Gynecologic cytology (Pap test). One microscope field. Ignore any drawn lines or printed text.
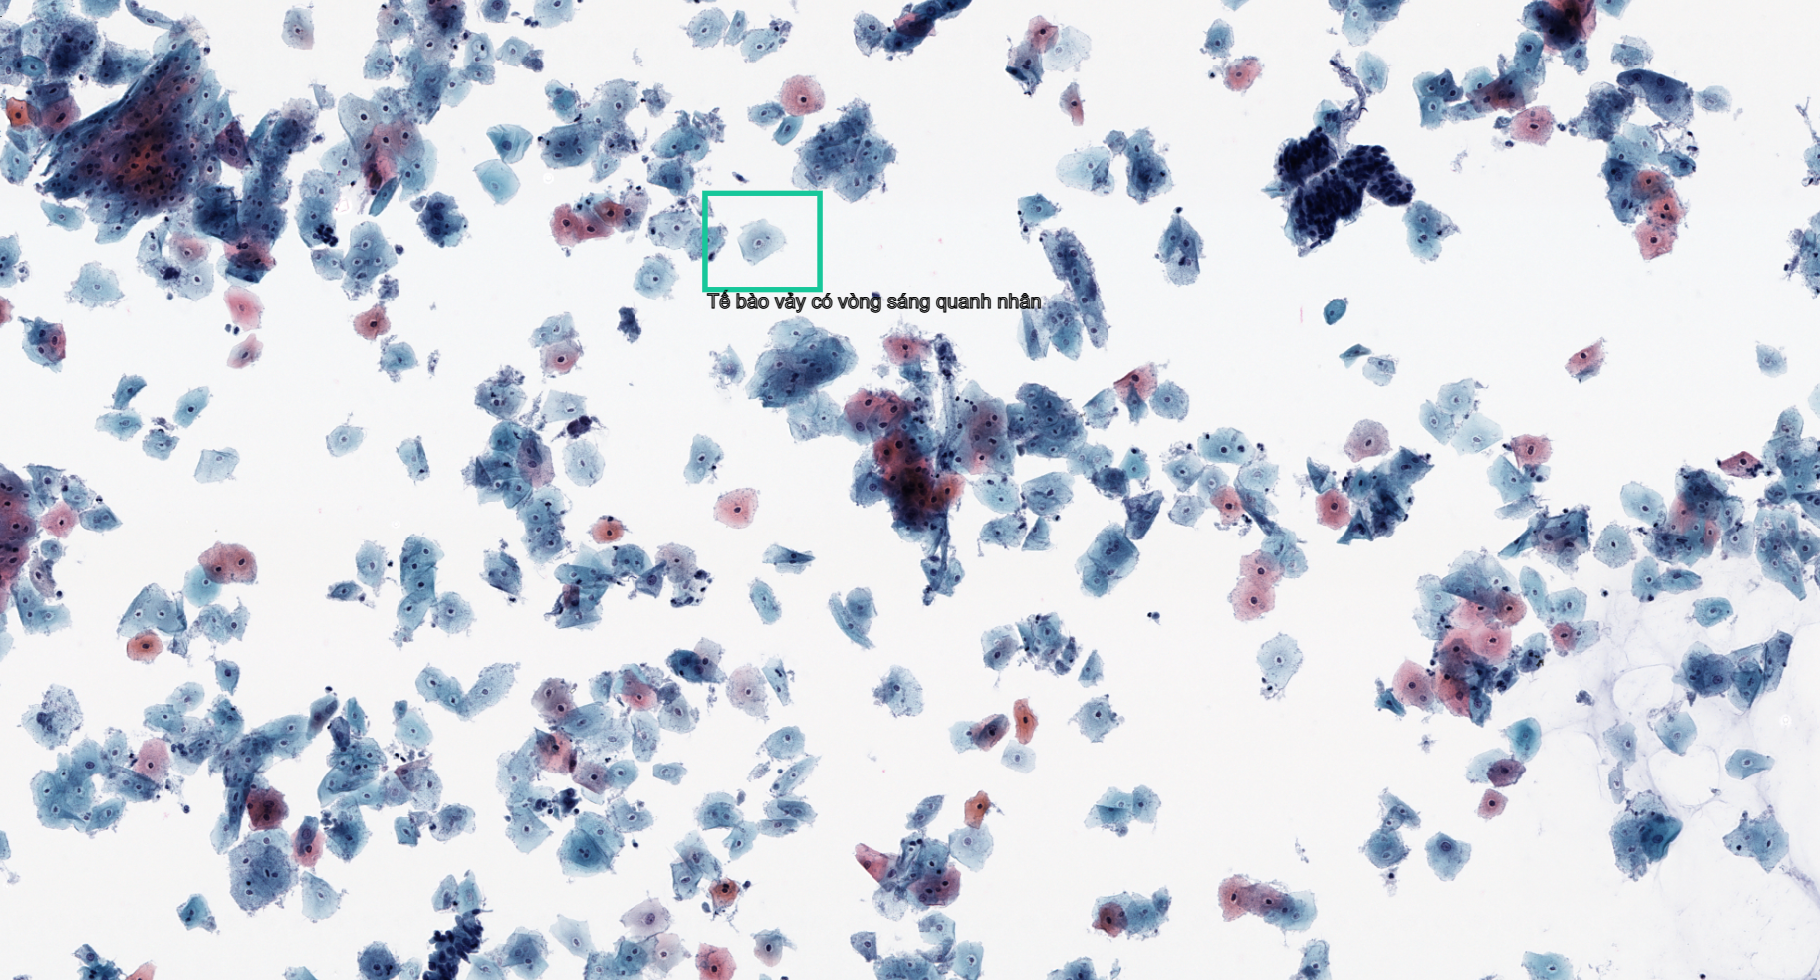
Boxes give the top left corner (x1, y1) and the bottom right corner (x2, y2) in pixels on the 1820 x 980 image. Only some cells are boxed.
1. Squamous cell(s) with a perinuclear halo: x1=254, y1=361, x2=422, y2=506
2. Squamous cell(s) with a perinuclear halo: x1=698, y1=672, x2=869, y2=816
3. Squamous cell(s) with a perinuclear halo: x1=705, y1=193, x2=820, y2=290
4. Squamous cell(s) with a perinuclear halo: x1=1199, y1=589, x2=1364, y2=733
5. Squamous cell(s) with a perinuclear halo: x1=1285, y1=374, x2=1438, y2=506